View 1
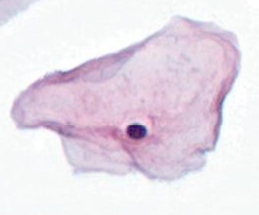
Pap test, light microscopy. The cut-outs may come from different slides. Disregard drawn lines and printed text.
This shows superficial squamous cell(s).
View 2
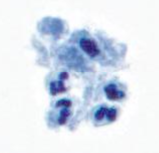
The finding here is polymorphonuclear neutrophil(s).
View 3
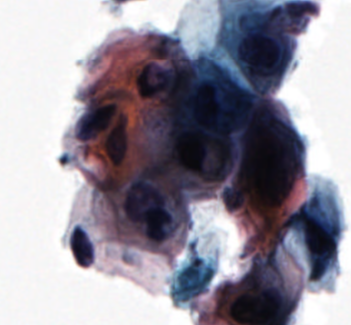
Seen here: ASC-US (category: epithelial cell abnormality, squamous).
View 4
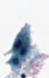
Interpretation: squamous metaplasia.
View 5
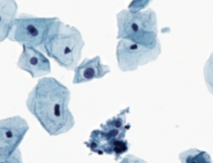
Intermediate squamous cell(s). Category: normal cellular component.
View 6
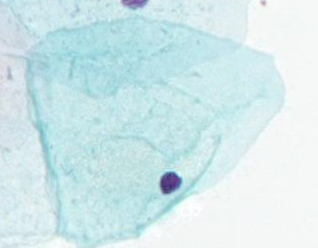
Interpretation: superficial squamous cell(s).